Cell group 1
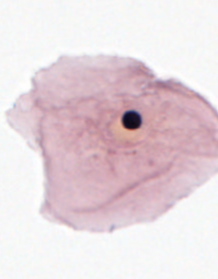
Papanicolaou-stained cervical cytology.
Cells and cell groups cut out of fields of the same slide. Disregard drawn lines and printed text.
{"finding": "superficial squamous cell(s)", "category": "normal cellular component"}
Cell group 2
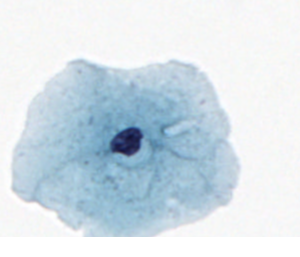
{"finding": "intermediate squamous cell(s)", "category": "normal cellular component"}
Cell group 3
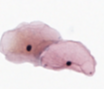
{"finding": "superficial squamous cell(s)", "category": "normal cellular component"}
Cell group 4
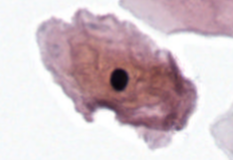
{"finding": "superficial squamous cell(s)", "category": "normal cellular component"}
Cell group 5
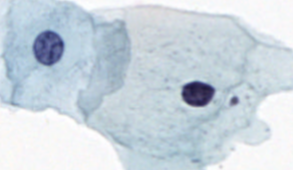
{"finding": "intermediate squamous cell(s)", "category": "normal cellular component"}